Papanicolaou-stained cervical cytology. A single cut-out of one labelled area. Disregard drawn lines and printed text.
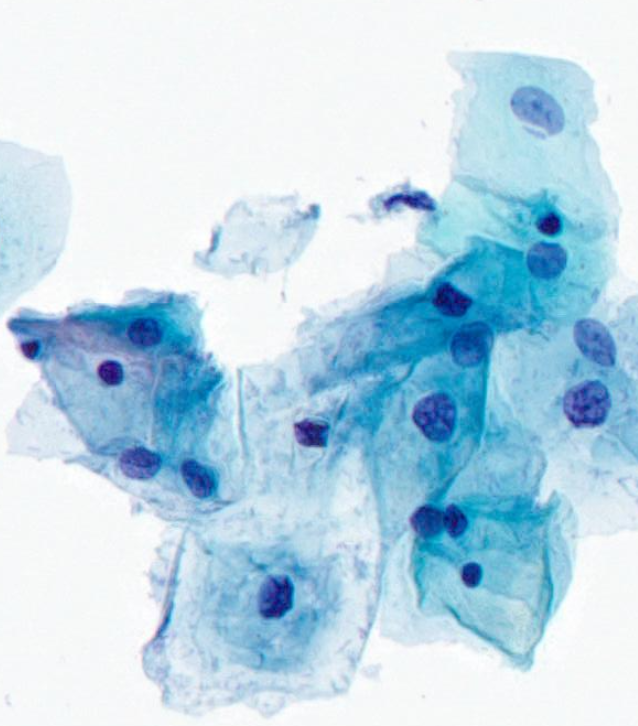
Finding: intermediate squamous cell(s)
Category: normal cellular component